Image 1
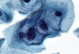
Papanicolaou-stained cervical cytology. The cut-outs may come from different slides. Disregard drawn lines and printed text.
Finding: low-grade squamous intraepithelial lesion (LSIL)
Category: epithelial cell abnormality, squamous
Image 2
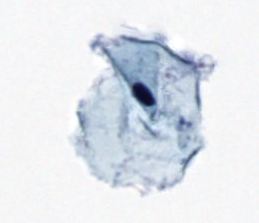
Finding: superficial squamous cell(s)
Category: normal cellular component
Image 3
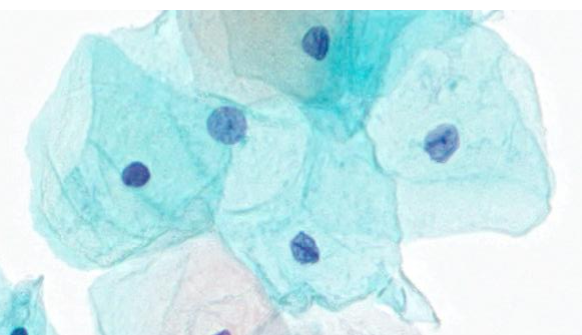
Finding: intermediate squamous cell(s)
Category: normal cellular component
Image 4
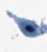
Finding: squamous metaplasia
Category: non-neoplastic finding
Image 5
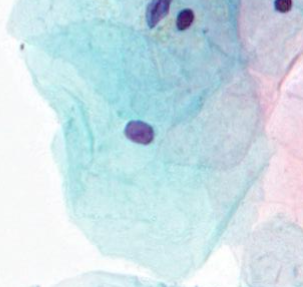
Finding: intermediate squamous cell(s)
Category: normal cellular component
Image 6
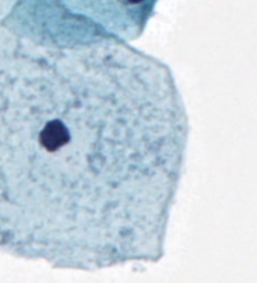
Finding: superficial squamous cell(s)
Category: normal cellular component